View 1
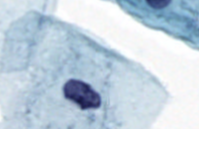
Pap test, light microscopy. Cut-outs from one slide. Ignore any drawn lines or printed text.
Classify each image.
Intermediate squamous cell(s). Category: normal cellular component.
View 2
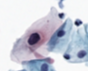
ASC-US. Category: epithelial cell abnormality, squamous.
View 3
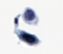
Seen here: atypical squamous cells, cannot exclude HSIL (ASC-H) (category: epithelial cell abnormality, squamous).
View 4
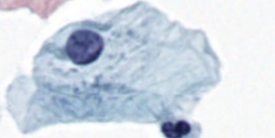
Seen here: intermediate squamous cell(s) (category: normal cellular component).
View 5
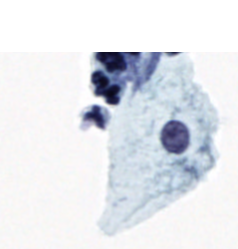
This shows intermediate squamous cell(s).
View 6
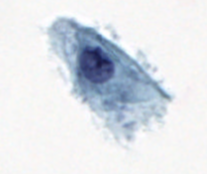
Intermediate squamous cell(s).
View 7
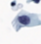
Seen here: LSIL (category: epithelial cell abnormality, squamous).
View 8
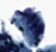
This shows endocervical cell(s).